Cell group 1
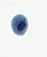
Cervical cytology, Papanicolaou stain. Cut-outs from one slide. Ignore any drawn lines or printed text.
{"finding": "squamous metaplasia", "category": "non-neoplastic finding"}
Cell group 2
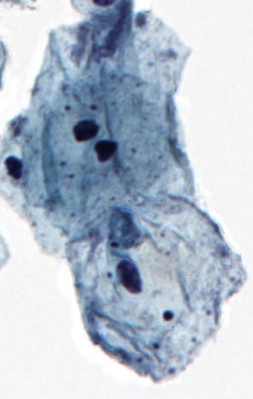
{"finding": "superficial squamous cell(s)", "category": "normal cellular component"}
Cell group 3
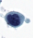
{"finding": "HSIL", "category": "epithelial cell abnormality, squamous"}